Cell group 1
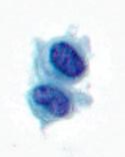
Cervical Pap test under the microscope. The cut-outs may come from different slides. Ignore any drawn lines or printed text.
Finding: histiocyte(s)
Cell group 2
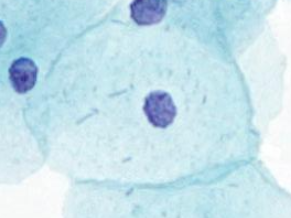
Finding: superficial squamous cell(s)
Category: normal cellular component
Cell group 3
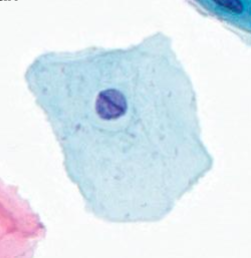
Finding: intermediate squamous cell(s)
Category: normal cellular component
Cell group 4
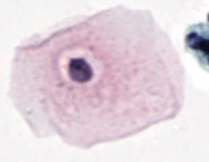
Finding: superficial squamous cell(s)
Category: normal cellular component